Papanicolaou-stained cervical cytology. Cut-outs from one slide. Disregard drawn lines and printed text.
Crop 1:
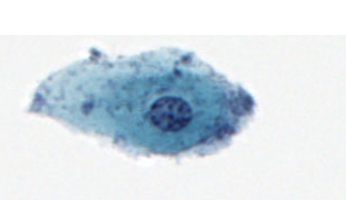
Interpretation: intermediate squamous cell(s).
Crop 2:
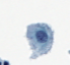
Squamous metaplasia. Category: non-neoplastic finding.
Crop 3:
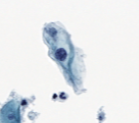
The finding here is squamous cell(s) with repair.
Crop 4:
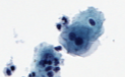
This shows intermediate squamous cell(s).
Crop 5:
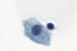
Read as squamous metaplasia.
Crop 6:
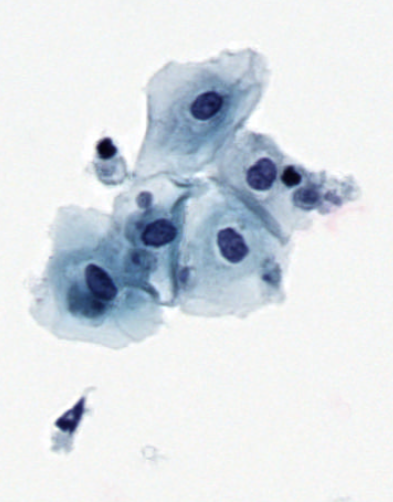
Intermediate squamous cell(s). Category: normal cellular component.